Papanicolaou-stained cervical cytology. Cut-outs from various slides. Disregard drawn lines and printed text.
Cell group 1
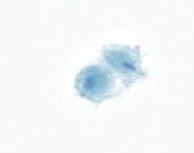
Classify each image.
The finding here is Trichomonas vaginalis.
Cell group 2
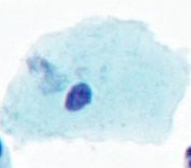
Seen here: intermediate squamous cell(s) (category: normal cellular component).
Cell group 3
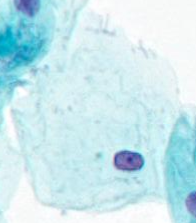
The finding here is intermediate squamous cell(s).
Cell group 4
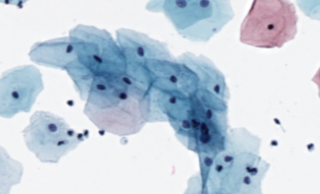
Intermediate squamous cell(s). Category: normal cellular component.
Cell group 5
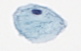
The finding here is intermediate squamous cell(s).